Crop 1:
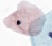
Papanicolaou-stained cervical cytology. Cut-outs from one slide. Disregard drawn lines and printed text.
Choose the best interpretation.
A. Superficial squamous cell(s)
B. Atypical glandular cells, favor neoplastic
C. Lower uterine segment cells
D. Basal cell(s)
A. Superficial squamous cell(s)
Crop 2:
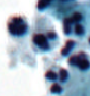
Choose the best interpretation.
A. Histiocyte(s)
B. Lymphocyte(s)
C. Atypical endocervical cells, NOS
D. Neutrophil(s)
D. Neutrophil(s)